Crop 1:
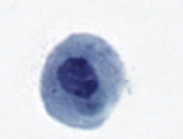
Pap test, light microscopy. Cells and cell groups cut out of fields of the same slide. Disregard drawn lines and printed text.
Finding: parabasal cell(s)
Category: normal cellular component
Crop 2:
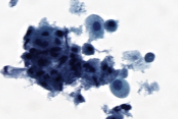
Finding: parabasal cell(s)
Category: normal cellular component
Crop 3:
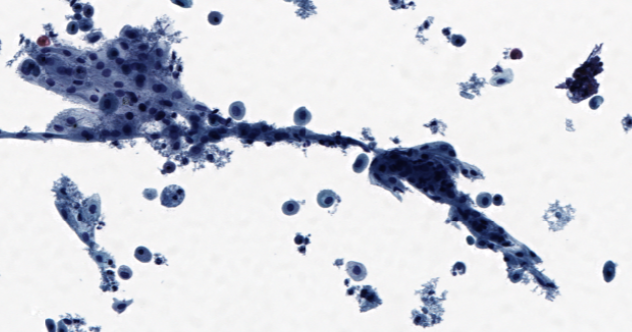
Finding: parabasal cell(s)
Category: normal cellular component
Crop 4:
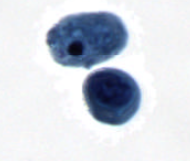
Finding: basal cell(s)
Category: normal cellular component
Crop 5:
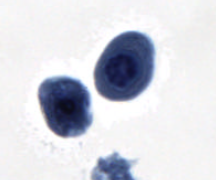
Finding: parabasal cell(s)
Category: normal cellular component
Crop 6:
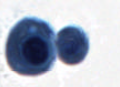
Finding: basal cell(s)
Category: normal cellular component
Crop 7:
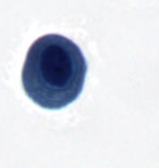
Finding: parabasal cell(s)
Category: normal cellular component
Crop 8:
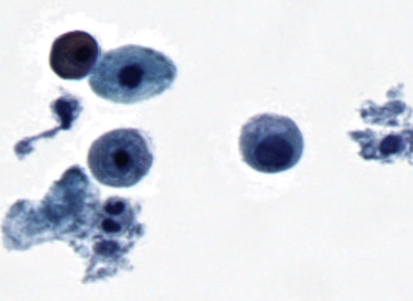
Finding: parabasal cell(s)
Category: normal cellular component